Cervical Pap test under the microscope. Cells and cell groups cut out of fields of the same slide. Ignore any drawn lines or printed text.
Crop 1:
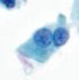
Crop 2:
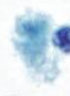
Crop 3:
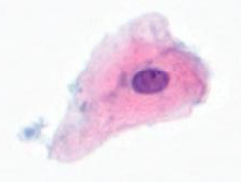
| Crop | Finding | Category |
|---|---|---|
| 1 | endocervical glandular cell(s) | normal cellular component |
| 2 | Trichomonas vaginalis | organism |
| 3 | superficial squamous cell(s) | normal cellular component |